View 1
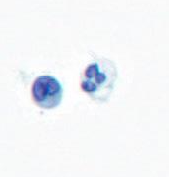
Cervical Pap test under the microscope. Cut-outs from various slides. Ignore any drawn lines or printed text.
The finding here is neutrophil(s).
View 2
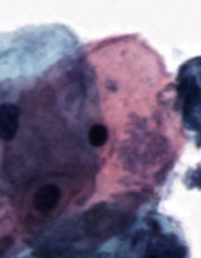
Read as superficial squamous cell(s).
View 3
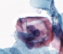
This shows LSIL.
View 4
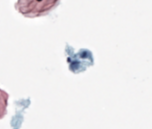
The finding here is Trichomonas vaginalis.